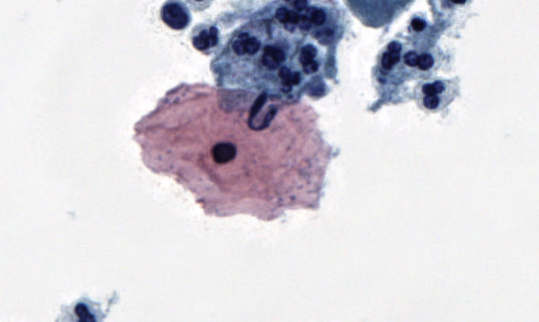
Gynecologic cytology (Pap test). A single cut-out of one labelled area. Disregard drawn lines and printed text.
The finding here is superficial squamous cell(s).